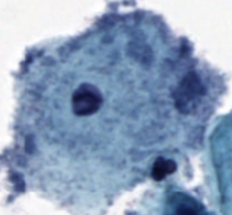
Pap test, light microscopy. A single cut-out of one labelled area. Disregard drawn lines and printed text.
{"finding": "Gardnerella vaginalis", "category": "organism"}